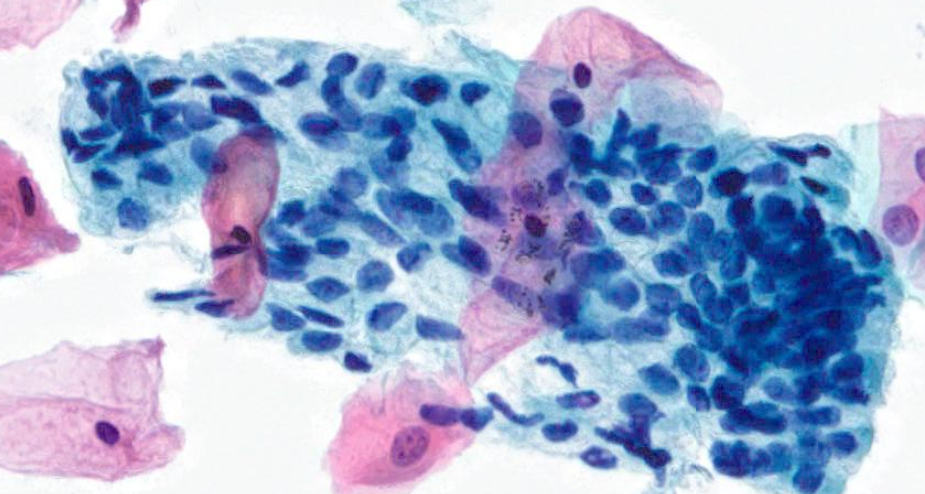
Gynecologic cytology (Pap test).
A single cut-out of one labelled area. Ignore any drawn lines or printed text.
Finding: endocervical glandular cell(s)
Category: normal cellular component